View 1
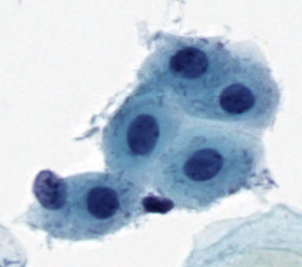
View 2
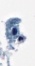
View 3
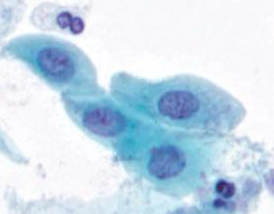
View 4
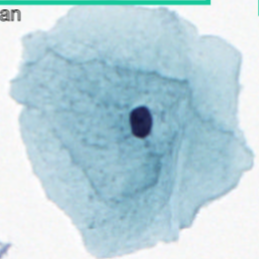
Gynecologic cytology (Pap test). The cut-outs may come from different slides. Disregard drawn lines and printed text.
{"view_1": "squamous metaplasia", "view_2": "squamous metaplasia", "view_3": "squamous metaplasia", "view_4": "intermediate squamous cell(s)"}